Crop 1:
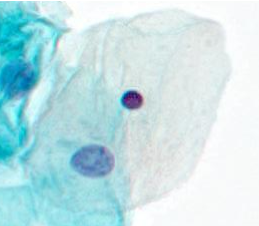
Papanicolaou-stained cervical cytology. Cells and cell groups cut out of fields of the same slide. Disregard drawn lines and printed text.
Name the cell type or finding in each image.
Seen here: intermediate squamous cell(s) (category: normal cellular component).
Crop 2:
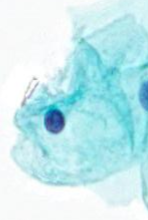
This shows superficial squamous cell(s).
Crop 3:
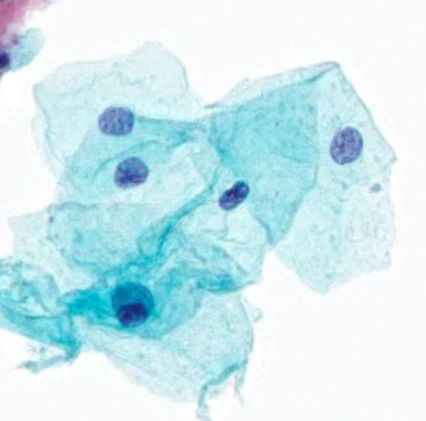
Intermediate squamous cell(s). Category: normal cellular component.
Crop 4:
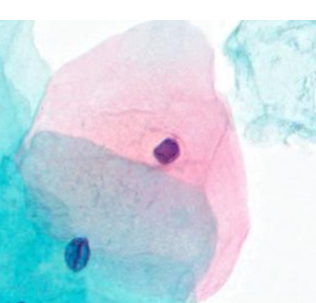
This shows superficial squamous cell(s).
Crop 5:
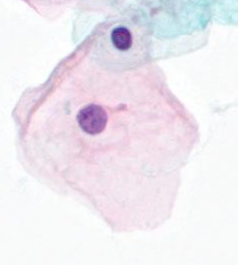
Read as superficial squamous cell(s).